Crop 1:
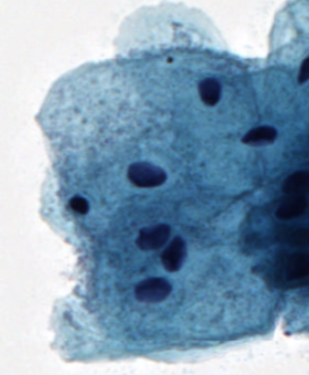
Cervical cytology, Papanicolaou stain.
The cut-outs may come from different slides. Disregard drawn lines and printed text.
{"finding": "intermediate squamous cell(s)", "category": "normal cellular component"}
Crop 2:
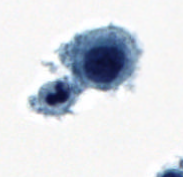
{"finding": "parabasal cell(s)", "category": "normal cellular component"}
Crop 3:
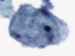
{"finding": "Gardnerella vaginalis", "category": "organism"}